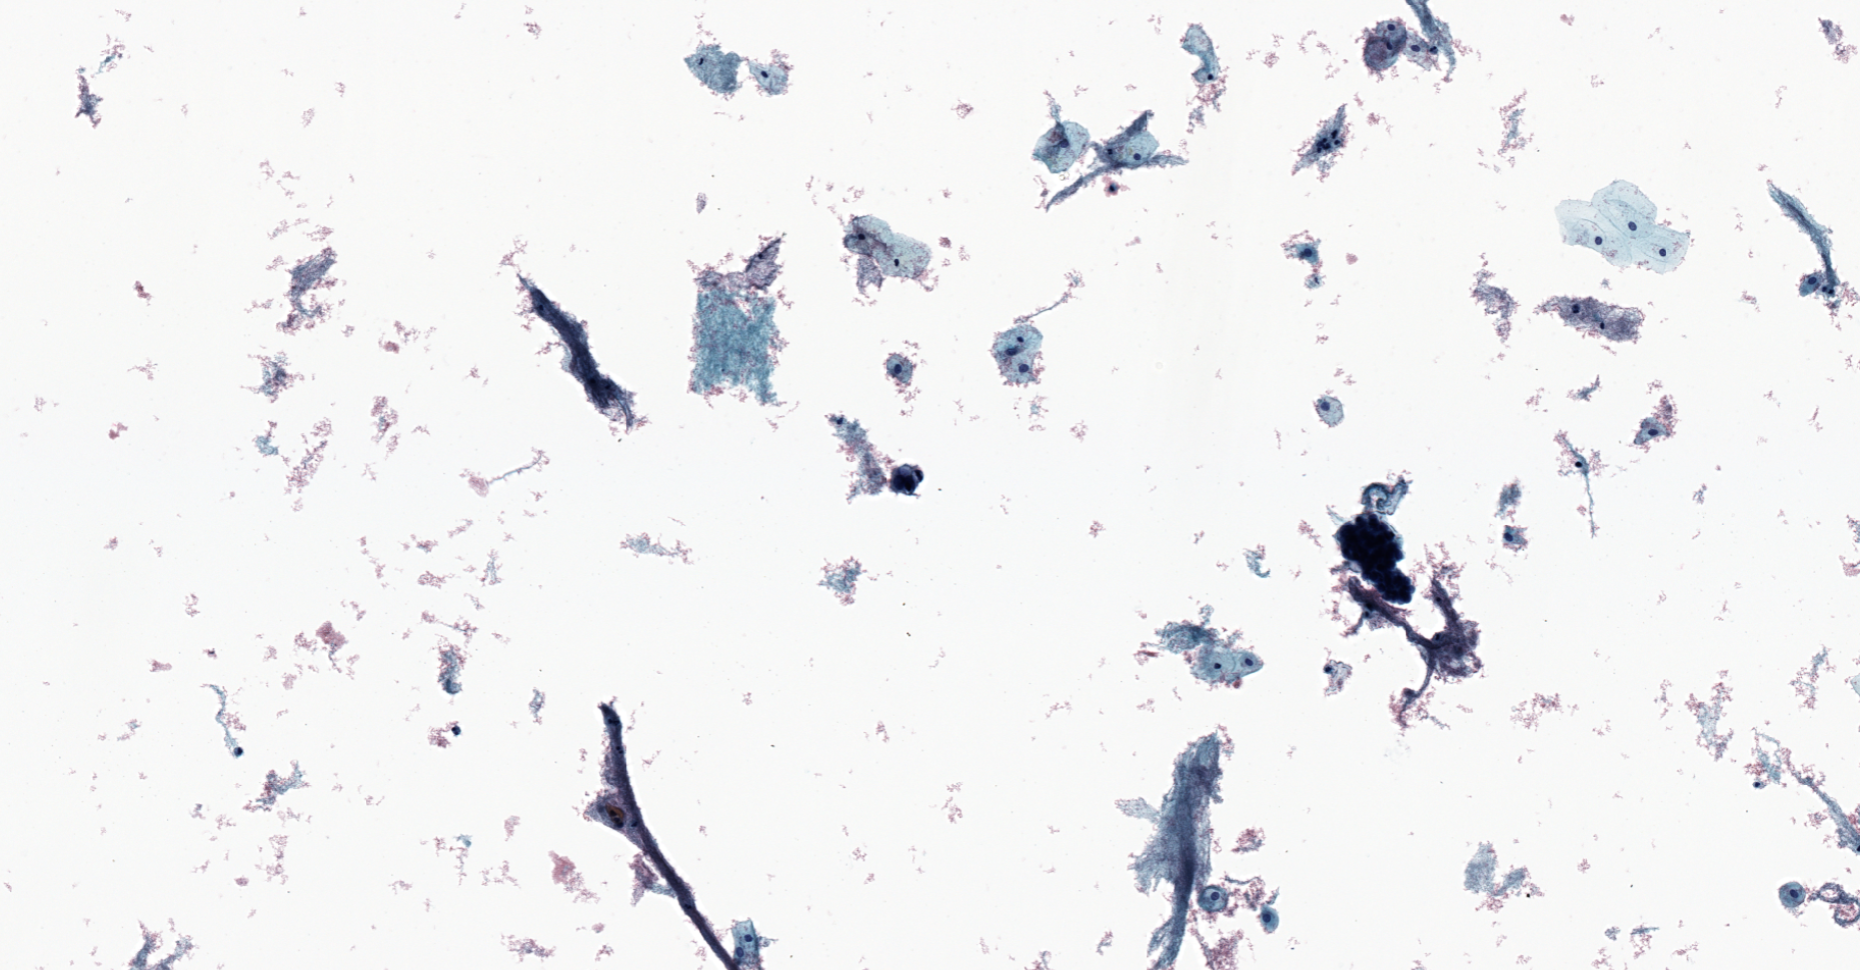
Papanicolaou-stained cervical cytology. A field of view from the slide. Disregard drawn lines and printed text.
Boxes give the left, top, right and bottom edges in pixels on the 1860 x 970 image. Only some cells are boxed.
Squamous metaplasia at left=868, top=338, right=952, bottom=405
Squamous metaplasia at left=1285, top=374, right=1392, bottom=462
Squamous metaplasia at left=1495, top=513, right=1542, bottom=558
Squamous metaplasia at left=1770, top=849, right=1823, bottom=949